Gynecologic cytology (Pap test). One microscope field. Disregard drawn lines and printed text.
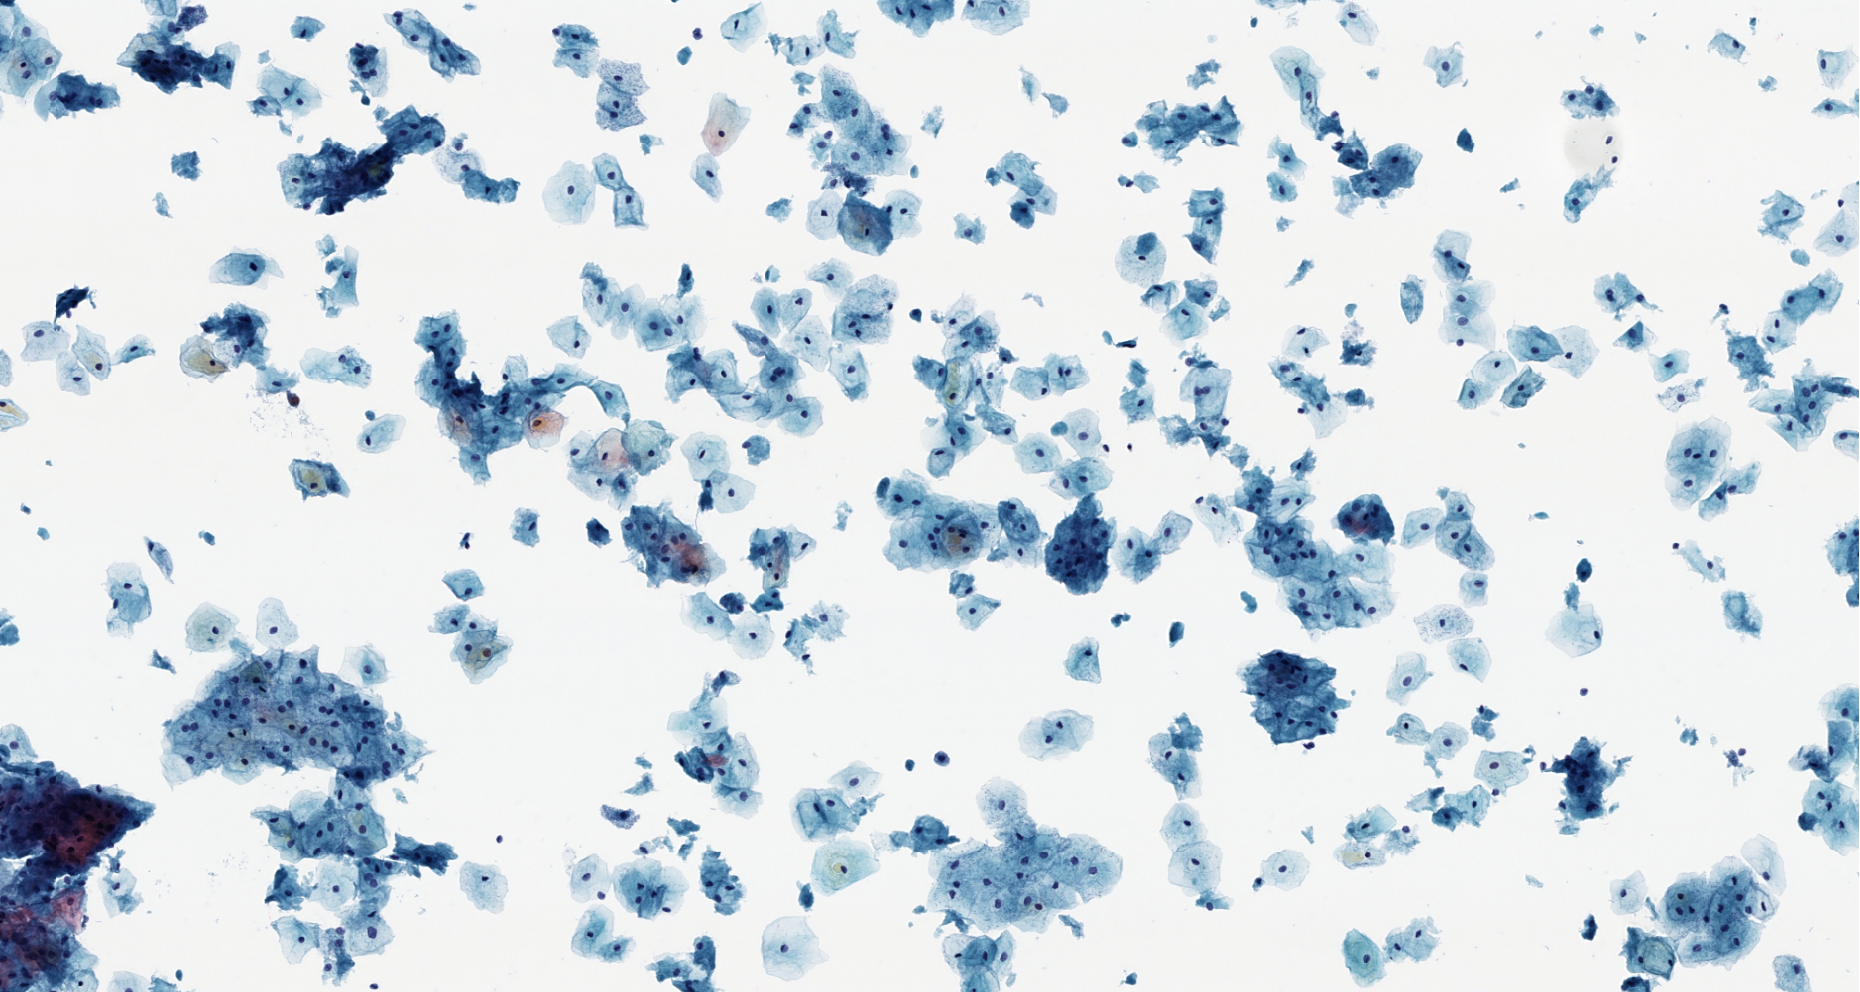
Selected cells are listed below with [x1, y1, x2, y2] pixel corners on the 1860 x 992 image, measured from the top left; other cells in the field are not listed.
1. Intermediate squamous cell(s): [526, 143, 616, 235]
2. Intermediate squamous cell(s): [668, 422, 774, 521]